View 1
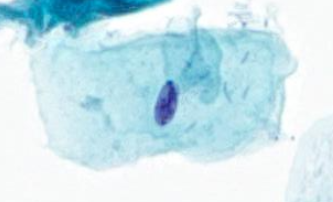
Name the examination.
Cervical Pap test under the microscope.
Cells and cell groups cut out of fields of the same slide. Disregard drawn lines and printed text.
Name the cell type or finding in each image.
The finding here is superficial squamous cell(s).
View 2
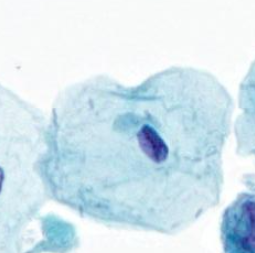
Seen here: superficial squamous cell(s) (category: normal cellular component).
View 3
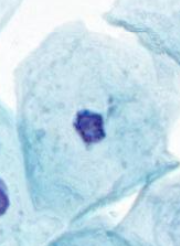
This shows superficial squamous cell(s).
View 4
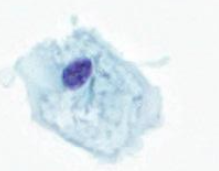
This shows superficial squamous cell(s).
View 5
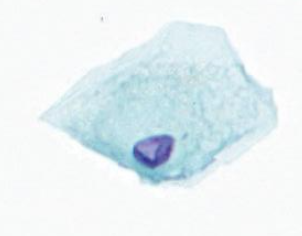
Read as superficial squamous cell(s).